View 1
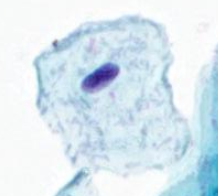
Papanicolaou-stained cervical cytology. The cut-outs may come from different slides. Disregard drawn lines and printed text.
Finding: superficial squamous cell(s)
Category: normal cellular component
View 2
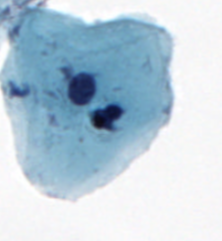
Finding: intermediate squamous cell(s)
Category: normal cellular component